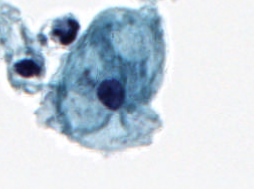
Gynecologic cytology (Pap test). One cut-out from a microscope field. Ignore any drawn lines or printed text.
Finding: intermediate squamous cell(s)
Category: normal cellular component